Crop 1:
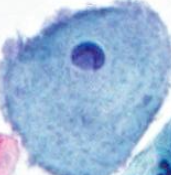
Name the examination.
Pap test, light microscopy.
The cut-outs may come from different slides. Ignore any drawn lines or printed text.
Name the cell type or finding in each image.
Read as Gardnerella vaginalis (shift in flora suggestive of bacterial vaginosis).
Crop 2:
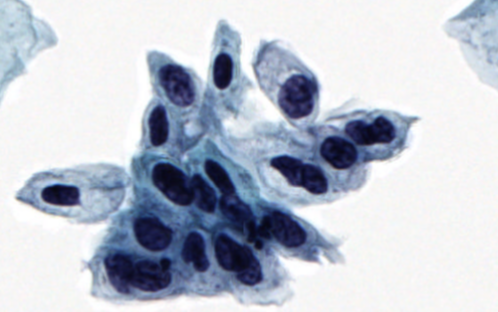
HSIL.
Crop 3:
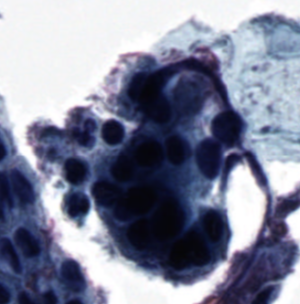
Read as endocervical cell(s).
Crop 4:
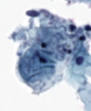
The finding here is Gardnerella vaginalis (shift in flora suggestive of bacterial vaginosis).
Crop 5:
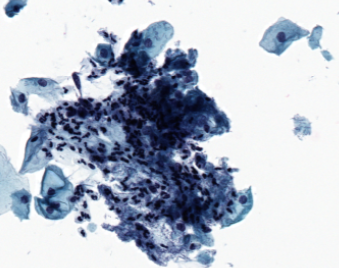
This shows polymorphonuclear neutrophil(s).